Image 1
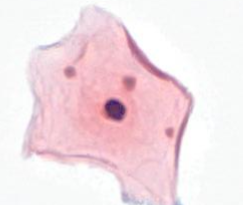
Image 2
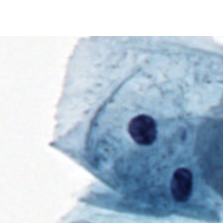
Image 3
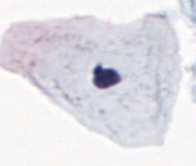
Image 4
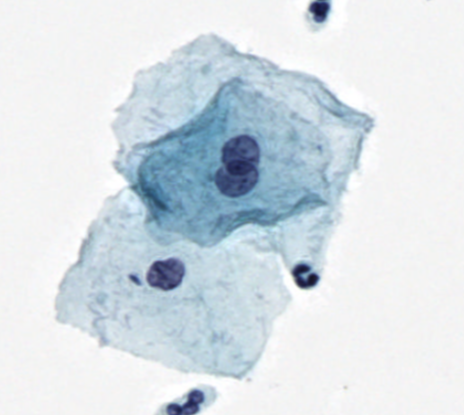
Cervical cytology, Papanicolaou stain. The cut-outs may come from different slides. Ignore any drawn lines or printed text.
Image 1: superficial squamous cell(s)
Image 2: intermediate squamous cell(s)
Image 3: superficial squamous cell(s)
Image 4: intermediate squamous cell(s)